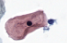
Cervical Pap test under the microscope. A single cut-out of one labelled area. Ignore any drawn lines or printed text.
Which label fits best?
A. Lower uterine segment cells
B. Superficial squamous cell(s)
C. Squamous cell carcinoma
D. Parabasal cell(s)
B. Superficial squamous cell(s)